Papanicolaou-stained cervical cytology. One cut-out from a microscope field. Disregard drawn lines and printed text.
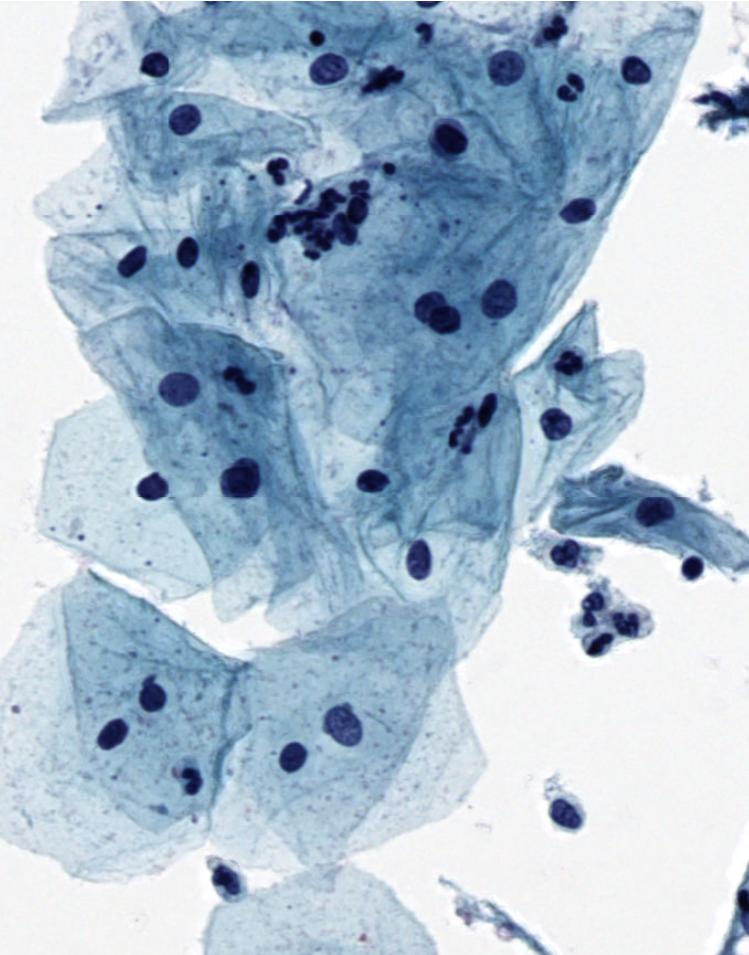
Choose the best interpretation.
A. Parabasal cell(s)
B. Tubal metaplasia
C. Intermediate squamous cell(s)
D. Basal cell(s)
C. Intermediate squamous cell(s)